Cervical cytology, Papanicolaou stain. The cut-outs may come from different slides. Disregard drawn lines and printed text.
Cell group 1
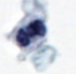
The finding here is neutrophil(s).
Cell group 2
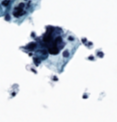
Low-grade squamous intraepithelial lesion (LSIL). Category: epithelial cell abnormality, squamous.
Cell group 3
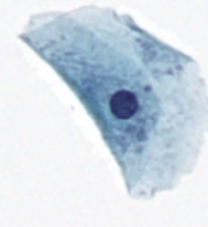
Seen here: intermediate squamous cell(s) (category: normal cellular component).
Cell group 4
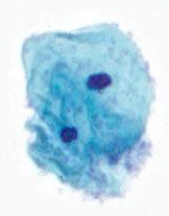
Seen here: intermediate squamous cell(s) (category: normal cellular component).